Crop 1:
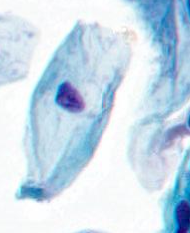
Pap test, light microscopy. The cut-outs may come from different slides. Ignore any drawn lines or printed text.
Read as ASC-US.
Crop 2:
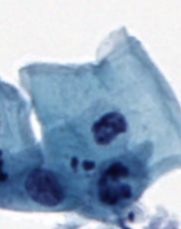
Read as intermediate squamous cell(s).
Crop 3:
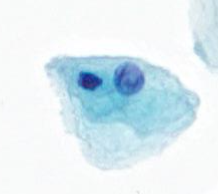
Seen here: intermediate squamous cell(s) (category: normal cellular component).